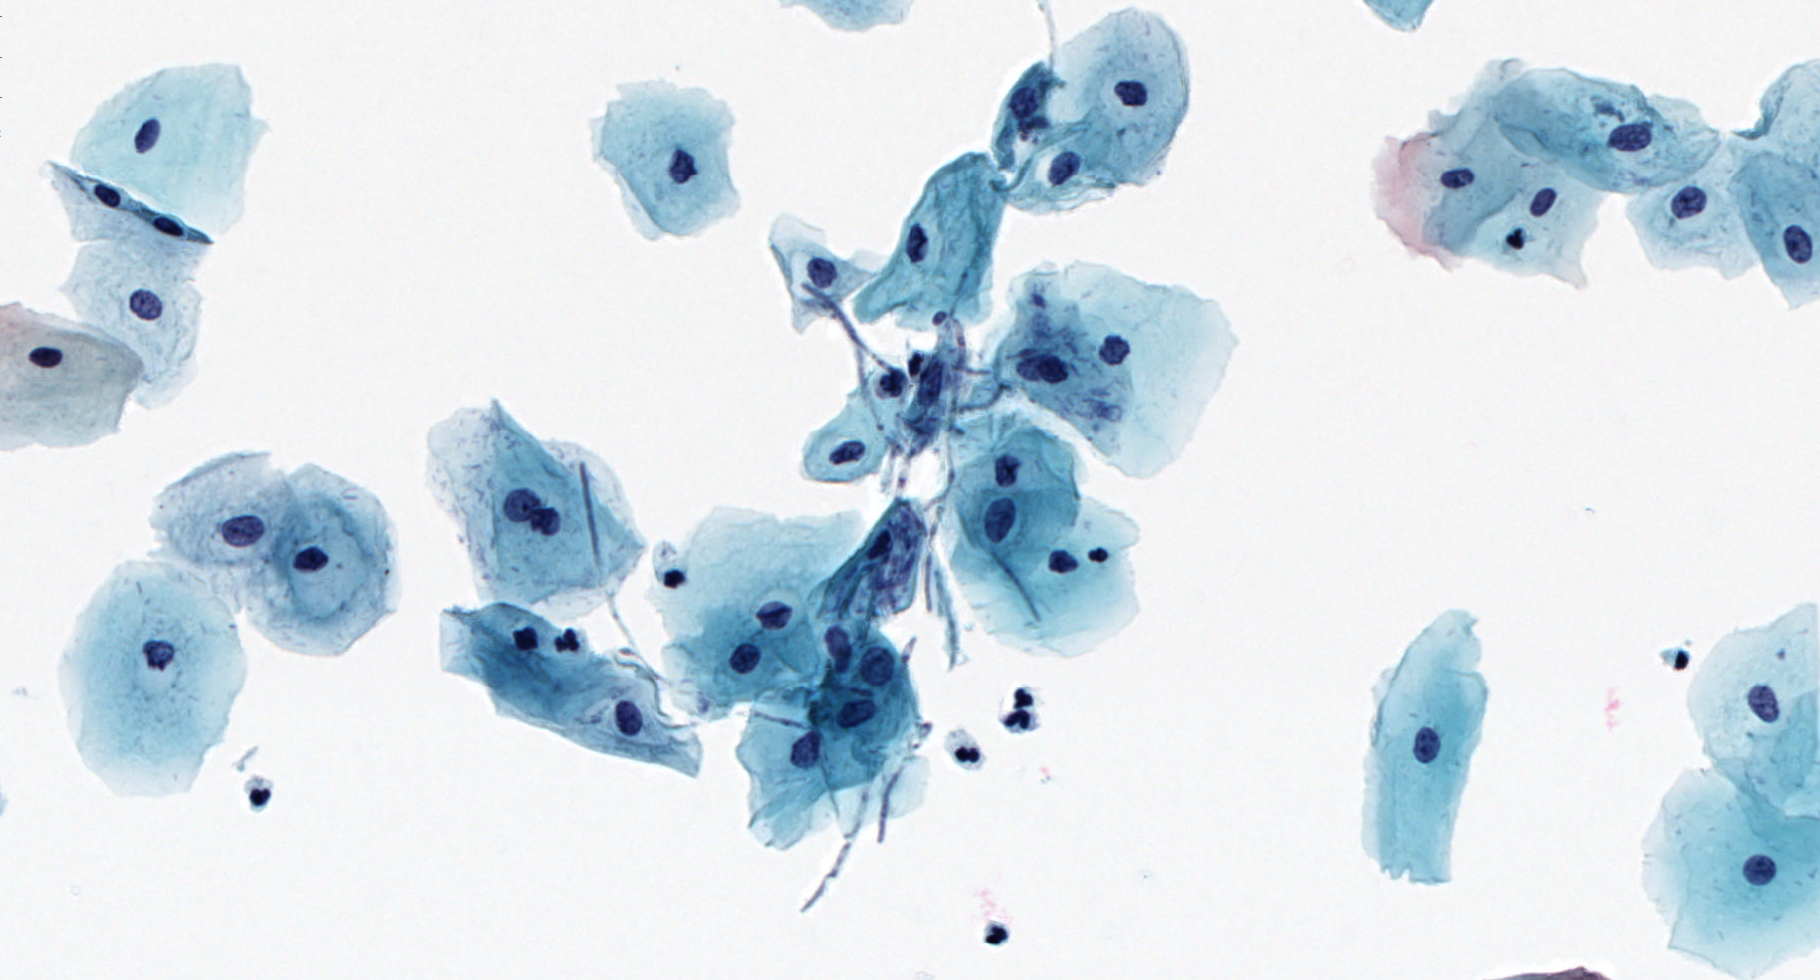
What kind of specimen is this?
Pap test, light microscopy.
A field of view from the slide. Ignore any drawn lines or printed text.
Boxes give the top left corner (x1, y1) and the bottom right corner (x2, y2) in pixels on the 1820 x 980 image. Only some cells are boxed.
Intermediate squamous cell(s) at x1=71, y1=41, x2=277, y2=274
Intermediate squamous cell(s) at x1=146, y1=437, x2=303, y2=600
Intermediate squamous cell(s) at x1=417, y1=380, x2=638, y2=612
Intermediate squamous cell(s) at x1=566, y1=61, x2=771, y2=260
Fungal organisms morphologically consistent with Candida spp. at x1=635, y1=34, x2=1243, y2=970
Intermediate squamous cell(s) at x1=1323, y1=624, x2=1566, y2=915
Intermediate squamous cell(s) at x1=1473, y1=6, x2=1700, y2=232
Intermediate squamous cell(s) at x1=1675, y1=598, x2=1820, y2=799